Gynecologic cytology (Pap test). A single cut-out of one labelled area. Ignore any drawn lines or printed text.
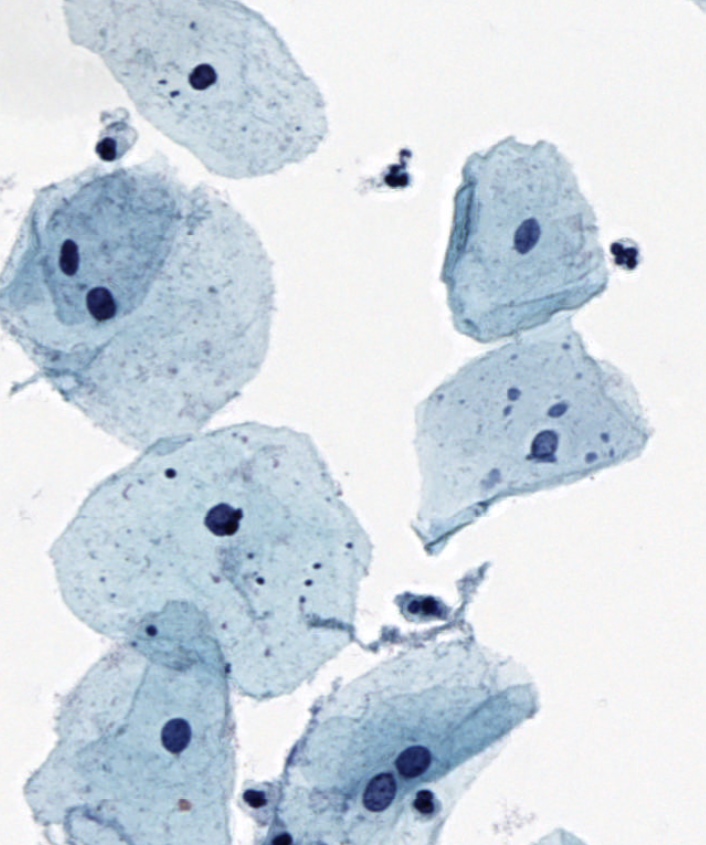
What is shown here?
Seen here: intermediate squamous cell(s) (category: normal cellular component).